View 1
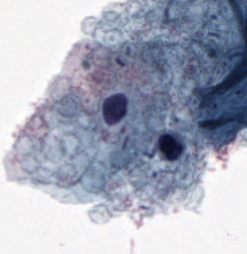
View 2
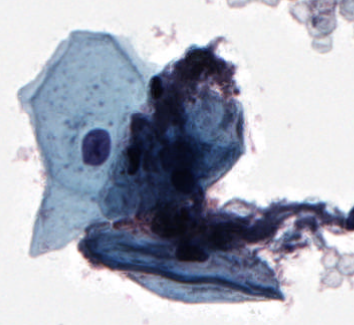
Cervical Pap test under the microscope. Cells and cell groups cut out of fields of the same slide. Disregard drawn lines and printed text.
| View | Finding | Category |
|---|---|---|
| 1 | intermediate squamous cell(s) | normal cellular component |
| 2 | intermediate squamous cell(s) | normal cellular component |